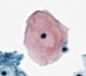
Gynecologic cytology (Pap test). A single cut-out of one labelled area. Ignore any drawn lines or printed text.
Superficial squamous cell(s). Category: normal cellular component.